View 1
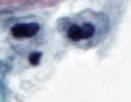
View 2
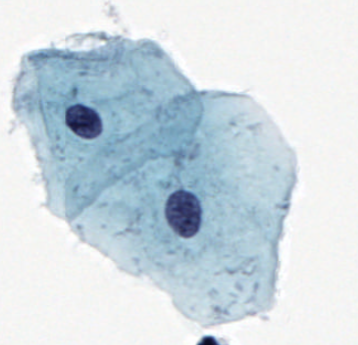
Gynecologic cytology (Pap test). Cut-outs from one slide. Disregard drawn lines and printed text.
{"view_1": "neutrophil(s)", "view_2": "intermediate squamous cell(s)"}